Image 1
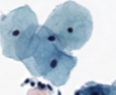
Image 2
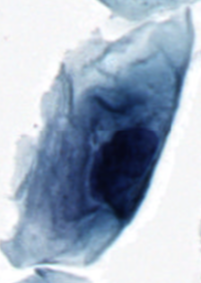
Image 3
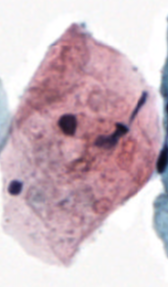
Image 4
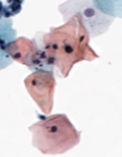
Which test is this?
Pap test, light microscopy.
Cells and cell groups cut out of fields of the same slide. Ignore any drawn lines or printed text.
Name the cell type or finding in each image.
Image 1: intermediate squamous cell(s)
Image 2: low-grade squamous intraepithelial lesion (LSIL)
Image 3: superficial squamous cell(s)
Image 4: superficial squamous cell(s)